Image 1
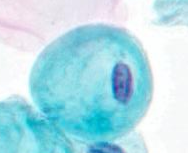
Pap test, light microscopy.
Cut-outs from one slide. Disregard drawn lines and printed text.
{"finding": "parabasal cell(s)", "category": "normal cellular component"}
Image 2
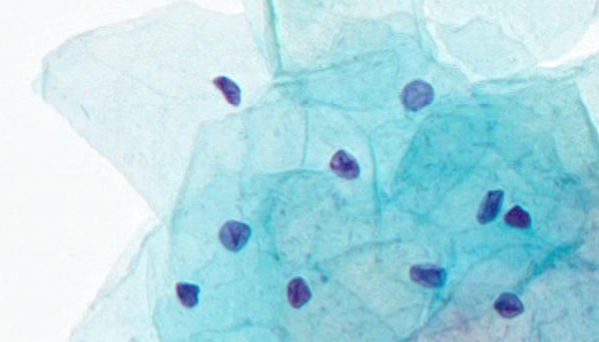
{"finding": "intermediate squamous cell(s)", "category": "normal cellular component"}
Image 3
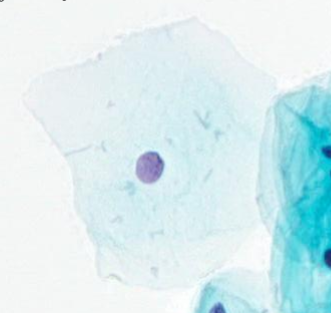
{"finding": "intermediate squamous cell(s)", "category": "normal cellular component"}
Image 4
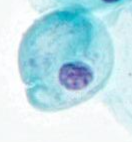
{"finding": "parabasal cell(s)", "category": "normal cellular component"}
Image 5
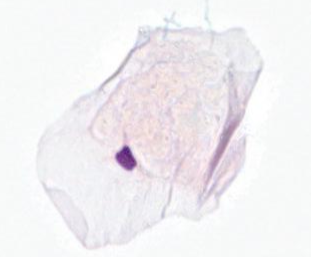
{"finding": "superficial squamous cell(s)", "category": "normal cellular component"}
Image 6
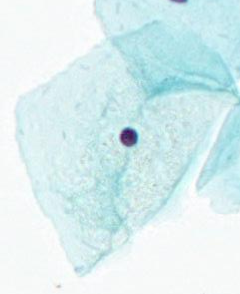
{"finding": "superficial squamous cell(s)", "category": "normal cellular component"}
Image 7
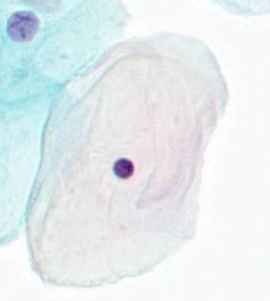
{"finding": "superficial squamous cell(s)", "category": "normal cellular component"}
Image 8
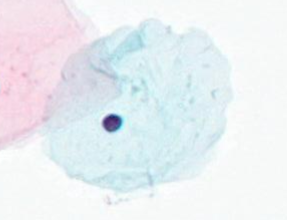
{"finding": "superficial squamous cell(s)", "category": "normal cellular component"}